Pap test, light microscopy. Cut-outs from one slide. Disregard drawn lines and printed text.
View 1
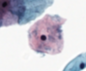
Finding: superficial squamous cell(s)
Category: normal cellular component
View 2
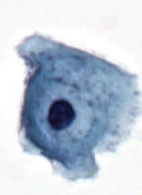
Finding: intermediate squamous cell(s)
Category: normal cellular component
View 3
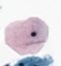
Finding: superficial squamous cell(s)
Category: normal cellular component
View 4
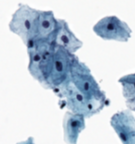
Finding: intermediate squamous cell(s)
Category: normal cellular component